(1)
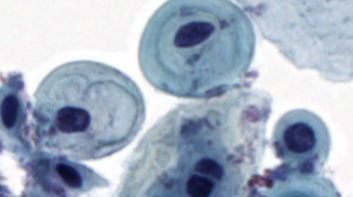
Cervical Pap test under the microscope.
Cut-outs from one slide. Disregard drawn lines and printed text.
Seen here: parabasal cell(s) (category: normal cellular component).
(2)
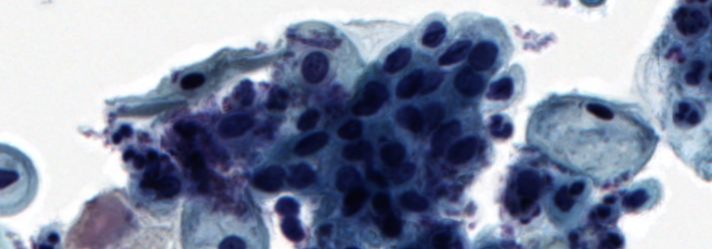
This shows high-grade squamous intraepithelial lesion (HSIL).
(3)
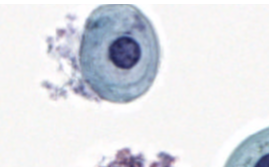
Parabasal cell(s). Category: normal cellular component.
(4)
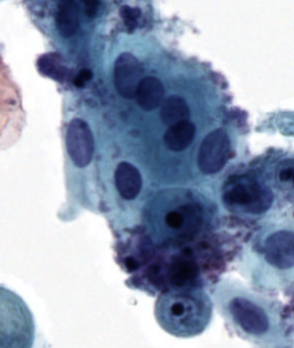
ASC-H.
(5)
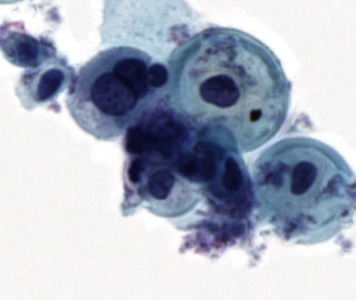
High-grade squamous intraepithelial lesion (HSIL). Category: epithelial cell abnormality, squamous.
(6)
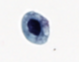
The finding here is high-grade squamous intraepithelial lesion (HSIL).
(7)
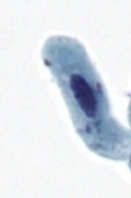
Squamous metaplasia. Category: non-neoplastic finding.
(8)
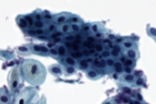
ASC-H. Category: epithelial cell abnormality, squamous.